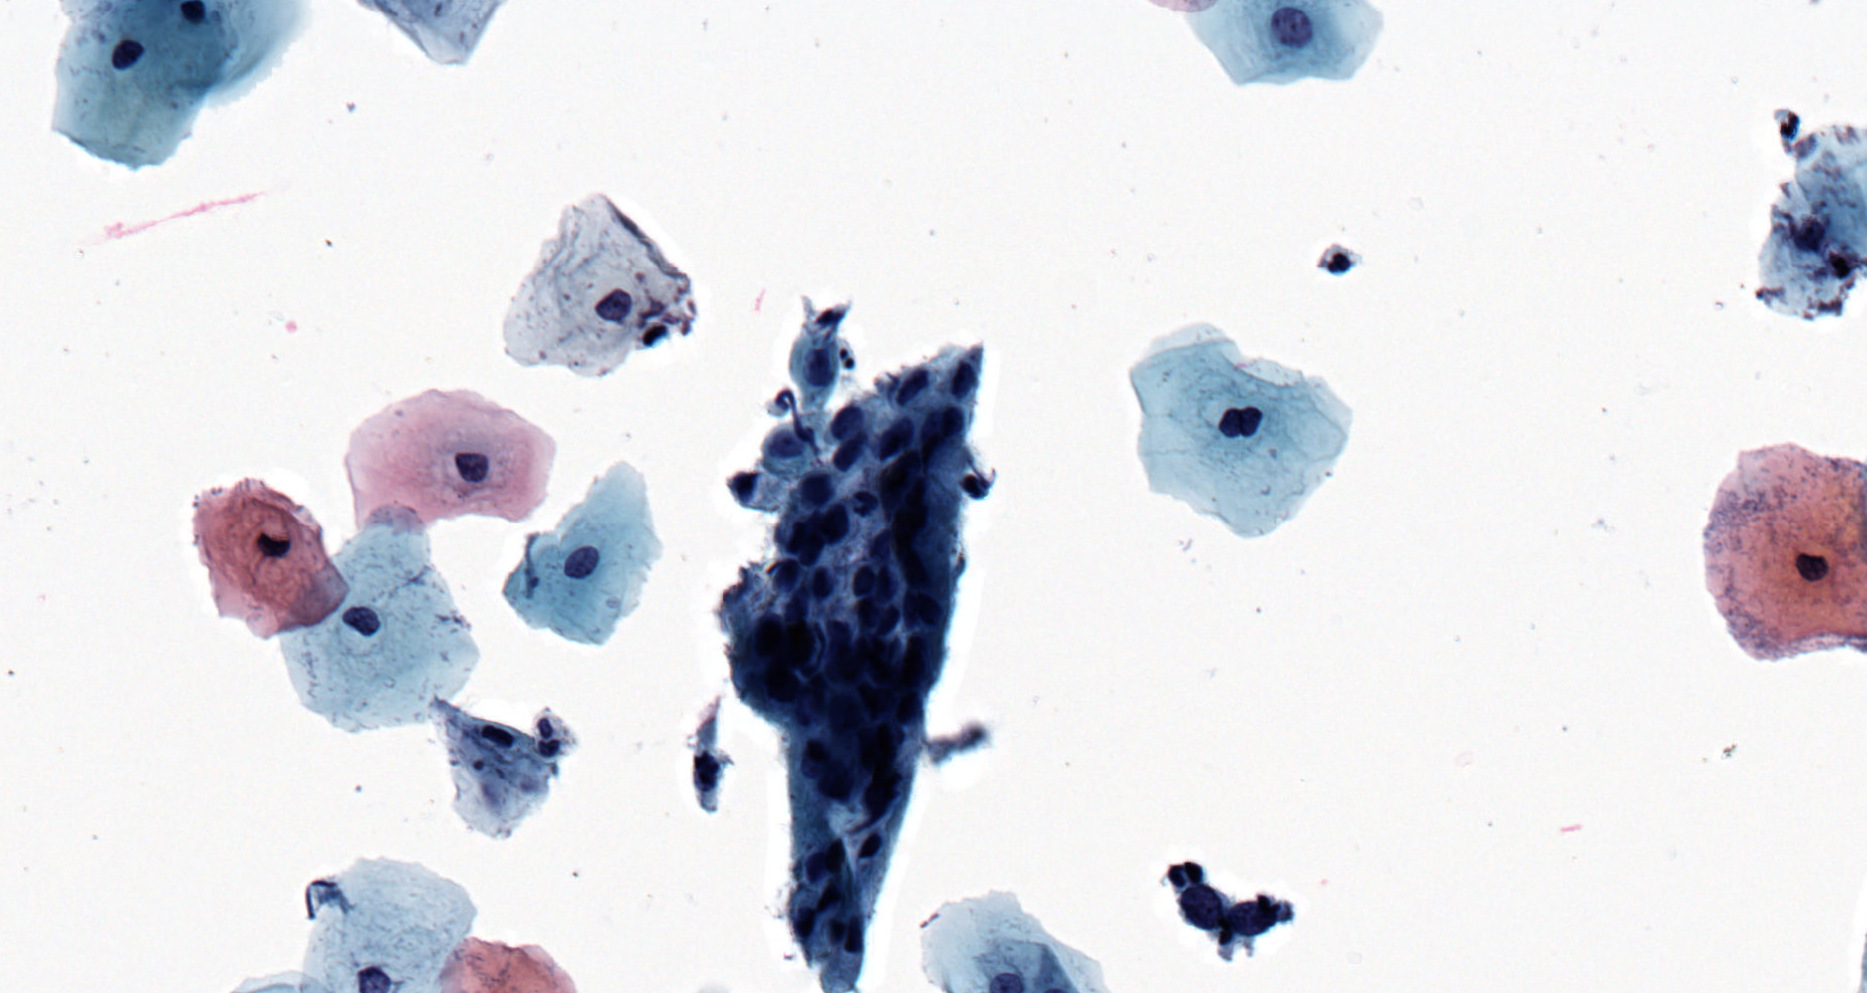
Papanicolaou-stained cervical cytology.
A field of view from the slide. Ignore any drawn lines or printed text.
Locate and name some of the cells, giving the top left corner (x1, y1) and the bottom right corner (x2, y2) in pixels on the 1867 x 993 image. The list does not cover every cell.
1. Superficial squamous cell(s): x1=135, y1=437, x2=362, y2=671
2. Endocervical glandular cell(s): x1=696, y1=256, x2=1004, y2=988
3. High-grade squamous intraepithelial lesion (HSIL): x1=1118, y1=821, x2=1320, y2=976
4. High-grade squamous intraepithelial lesion (HSIL): x1=1142, y1=830, x2=1333, y2=993